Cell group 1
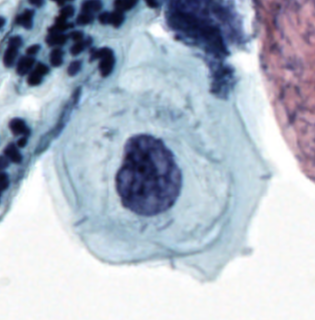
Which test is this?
Cervical Pap test under the microscope.
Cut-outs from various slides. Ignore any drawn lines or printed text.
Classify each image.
This shows low-grade squamous intraepithelial lesion (LSIL).
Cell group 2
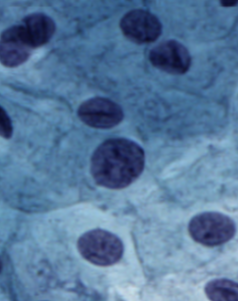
Read as ASC-US.
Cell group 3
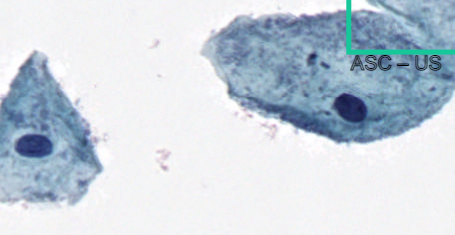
This shows intermediate squamous cell(s).